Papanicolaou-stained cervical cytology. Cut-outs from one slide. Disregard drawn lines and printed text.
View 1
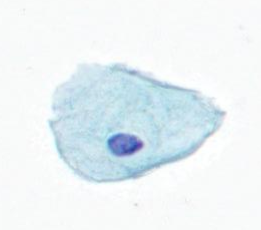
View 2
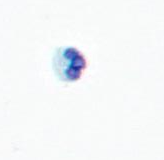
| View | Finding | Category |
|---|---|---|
| 1 | intermediate squamous cell(s) | normal cellular component |
| 2 | neutrophil(s) | - |